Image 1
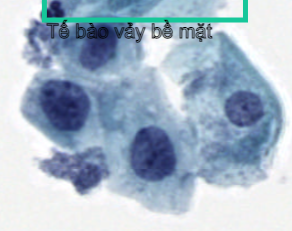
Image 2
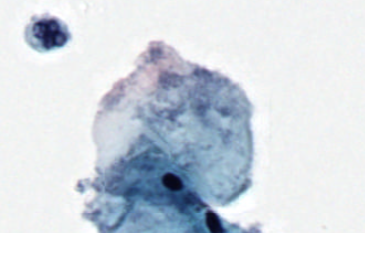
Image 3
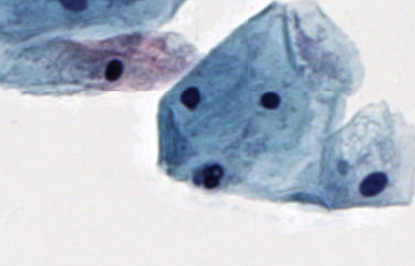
Papanicolaou-stained cervical cytology.
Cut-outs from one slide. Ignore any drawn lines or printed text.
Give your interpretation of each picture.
Image 1: atypical squamous cells, cannot exclude HSIL (ASC-H)
Image 2: superficial squamous cell(s)
Image 3: superficial squamous cell(s)